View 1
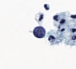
Papanicolaou-stained cervical cytology.
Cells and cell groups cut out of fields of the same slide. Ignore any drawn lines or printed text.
The finding here is atypical squamous cells, cannot exclude HSIL (ASC-H).
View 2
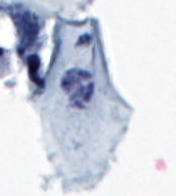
Seen here: intermediate squamous cell(s) (category: normal cellular component).
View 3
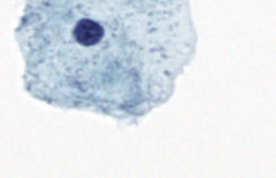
Intermediate squamous cell(s).